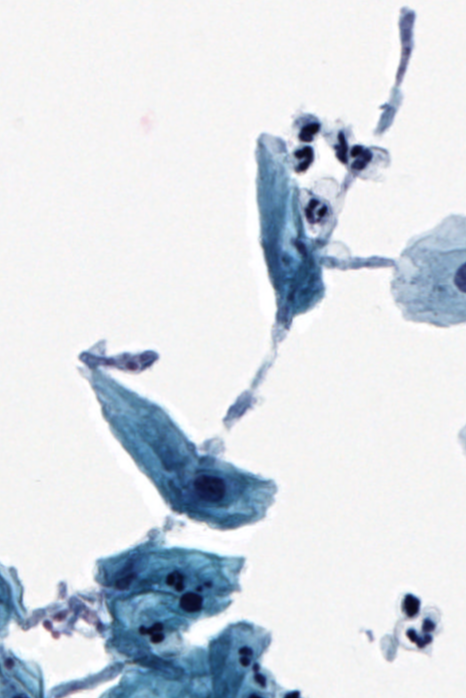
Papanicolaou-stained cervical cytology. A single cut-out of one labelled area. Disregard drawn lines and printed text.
Candida spp. Category: organism.